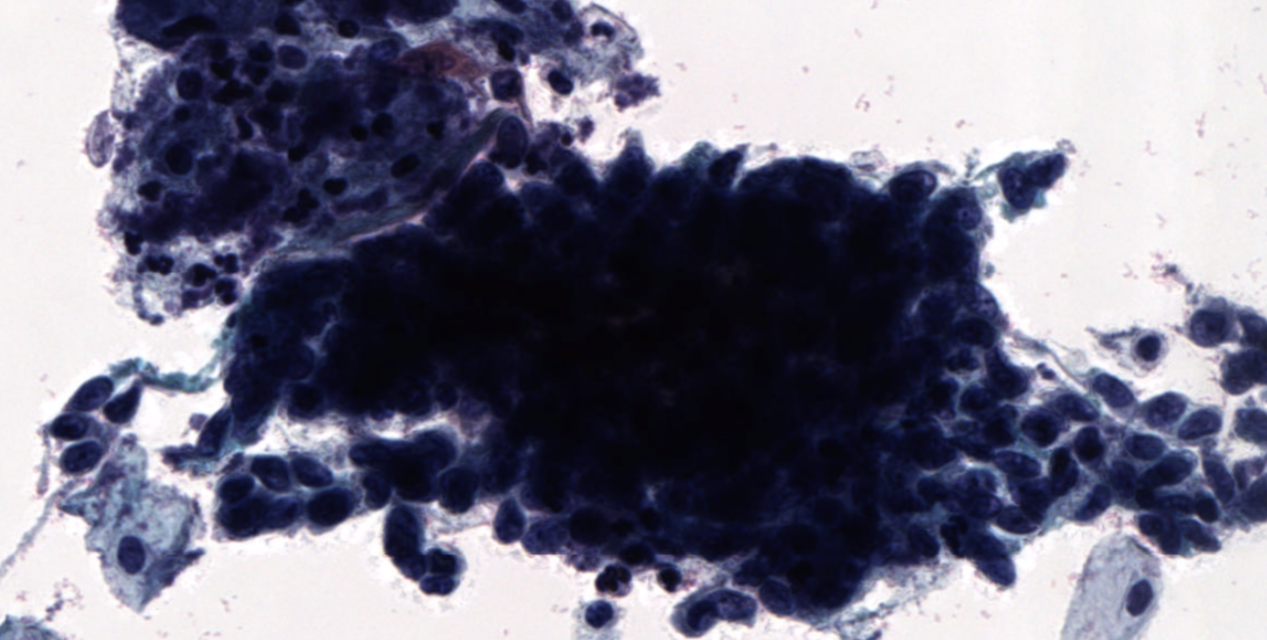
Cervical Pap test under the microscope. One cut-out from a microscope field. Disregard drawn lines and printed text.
Finding: endocervical cell(s)
Category: normal cellular component